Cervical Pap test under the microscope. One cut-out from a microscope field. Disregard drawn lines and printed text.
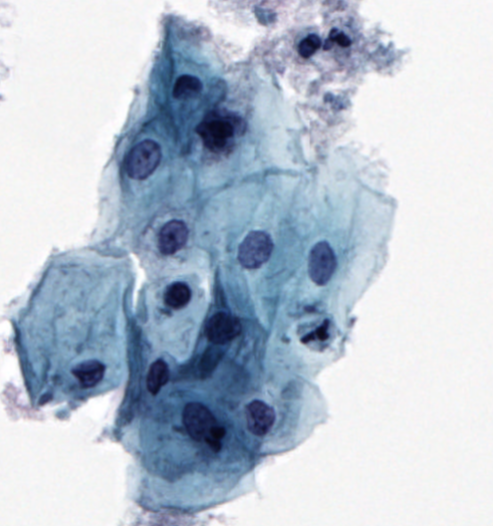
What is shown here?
Intermediate squamous cell(s).